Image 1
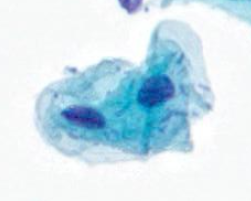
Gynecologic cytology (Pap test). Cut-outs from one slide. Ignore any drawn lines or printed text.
Interpretation: atypical squamous cells of undetermined significance (ASC-US).
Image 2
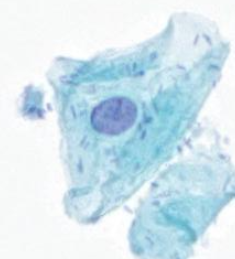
Seen here: intermediate squamous cell(s) (category: normal cellular component).
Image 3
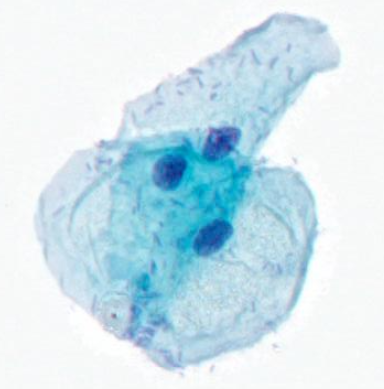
Seen here: intermediate squamous cell(s) (category: normal cellular component).
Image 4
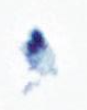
The finding here is neutrophil(s).
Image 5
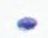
The finding here is lymphocyte(s).
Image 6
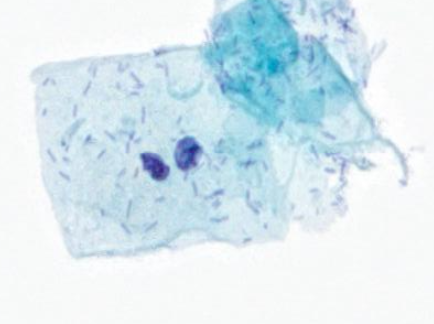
Superficial squamous cell(s). Category: normal cellular component.